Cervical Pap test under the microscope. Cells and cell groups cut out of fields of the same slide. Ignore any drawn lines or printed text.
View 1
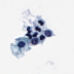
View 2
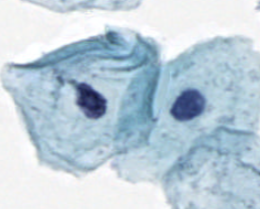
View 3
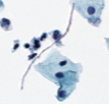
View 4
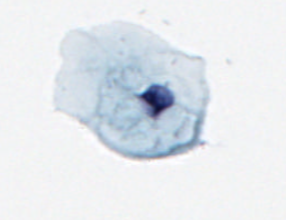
View 1: polymorphonuclear neutrophil(s)
View 2: intermediate squamous cell(s)
View 3: Candida spp.
View 4: intermediate squamous cell(s)